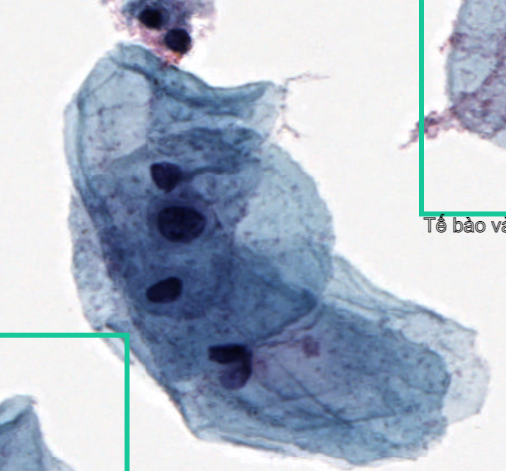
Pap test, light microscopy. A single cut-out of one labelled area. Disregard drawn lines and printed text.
Finding: intermediate squamous cell(s)
Category: normal cellular component